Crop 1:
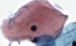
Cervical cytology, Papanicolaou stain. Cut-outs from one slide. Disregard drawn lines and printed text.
Seen here: superficial squamous cell(s) (category: normal cellular component).
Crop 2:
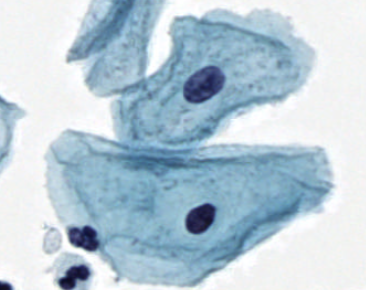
Intermediate squamous cell(s).
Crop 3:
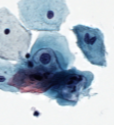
Low-grade squamous intraepithelial lesion (LSIL). Category: epithelial cell abnormality, squamous.
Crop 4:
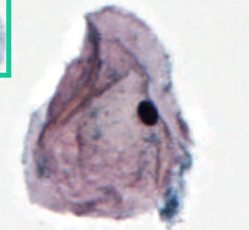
This shows superficial squamous cell(s).
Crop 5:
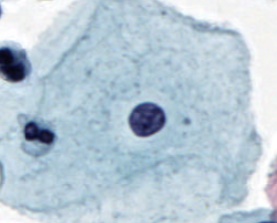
Read as intermediate squamous cell(s).